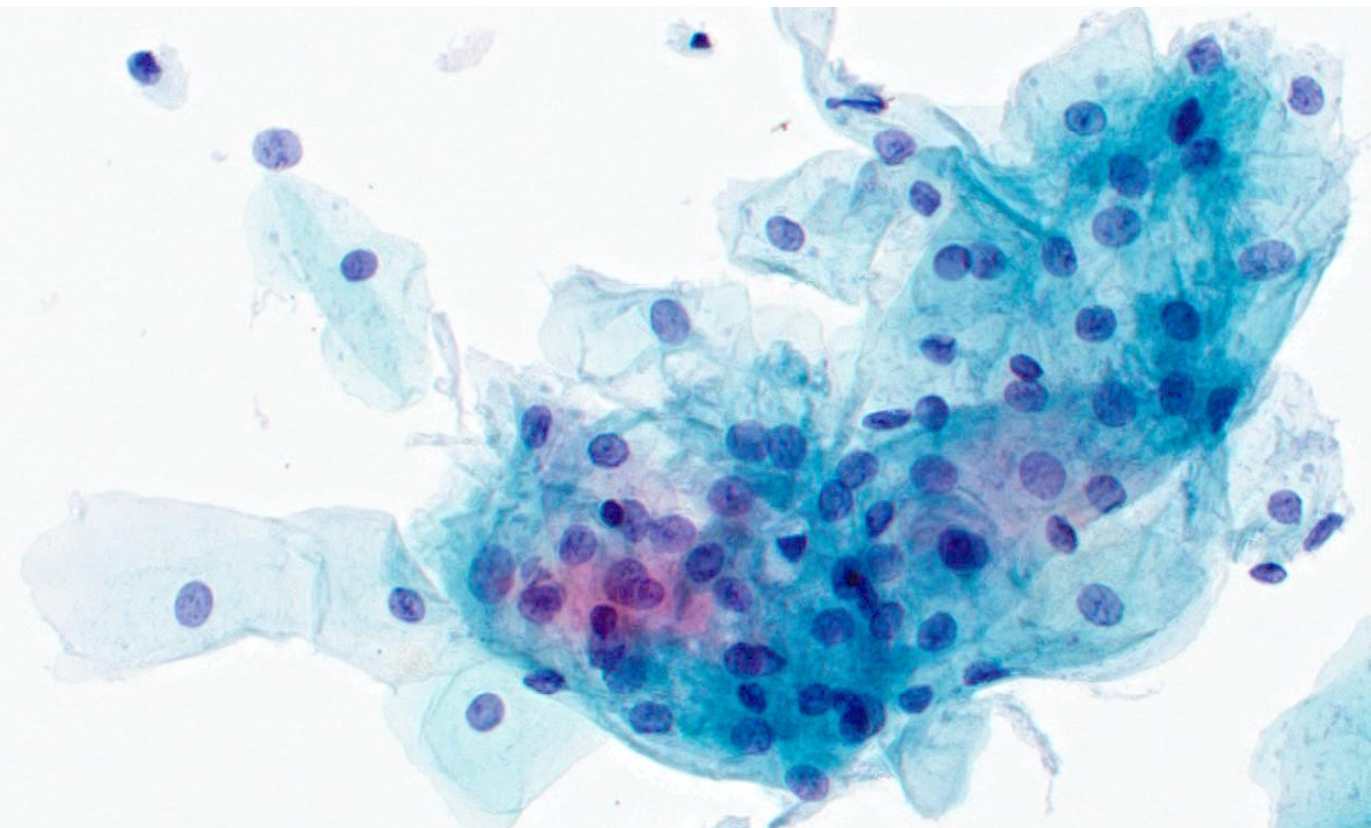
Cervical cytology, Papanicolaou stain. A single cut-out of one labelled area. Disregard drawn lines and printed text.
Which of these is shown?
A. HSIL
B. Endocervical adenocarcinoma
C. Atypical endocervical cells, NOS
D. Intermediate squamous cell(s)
D. Intermediate squamous cell(s)